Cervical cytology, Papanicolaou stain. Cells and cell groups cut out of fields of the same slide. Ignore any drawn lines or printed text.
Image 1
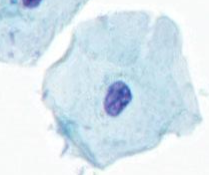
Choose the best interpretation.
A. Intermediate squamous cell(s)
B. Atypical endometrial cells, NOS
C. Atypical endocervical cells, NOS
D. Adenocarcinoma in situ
A. Intermediate squamous cell(s)
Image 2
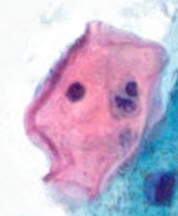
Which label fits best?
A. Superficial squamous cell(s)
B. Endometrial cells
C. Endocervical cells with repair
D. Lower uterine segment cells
A. Superficial squamous cell(s)
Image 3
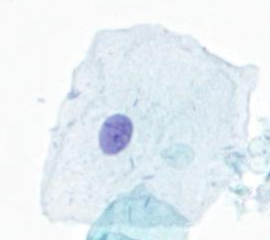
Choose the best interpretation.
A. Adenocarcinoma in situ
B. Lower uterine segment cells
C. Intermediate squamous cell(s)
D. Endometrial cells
C. Intermediate squamous cell(s)